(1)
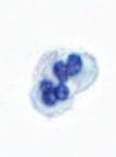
Cervical Pap test under the microscope.
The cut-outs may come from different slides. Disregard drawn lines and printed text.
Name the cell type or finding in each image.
Interpretation: neutrophil(s).
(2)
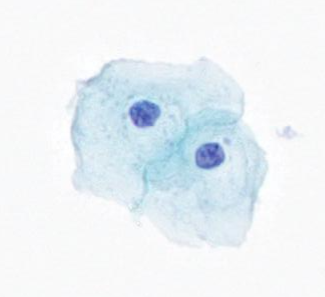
This shows intermediate squamous cell(s).
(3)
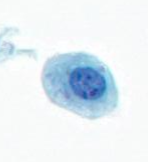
Squamous metaplasia.
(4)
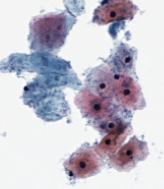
Interpretation: Gardnerella vaginalis.
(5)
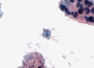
Interpretation: Trichomonas vaginalis.